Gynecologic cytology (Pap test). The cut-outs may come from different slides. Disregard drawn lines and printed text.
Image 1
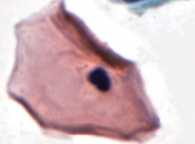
Read as superficial squamous cell(s).
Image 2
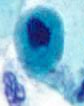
This shows ASC-US.
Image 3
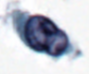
This shows atypical squamous cells, cannot exclude HSIL (ASC-H).
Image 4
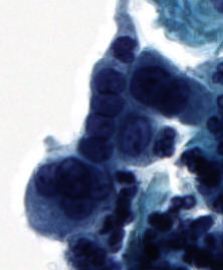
The finding here is high-grade squamous intraepithelial lesion (HSIL).
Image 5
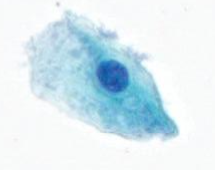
Read as intermediate squamous cell(s).
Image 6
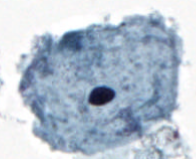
Read as superficial squamous cell(s).
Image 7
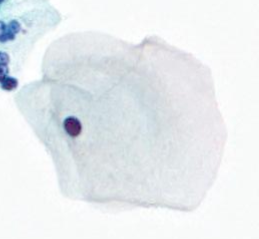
Superficial squamous cell(s).
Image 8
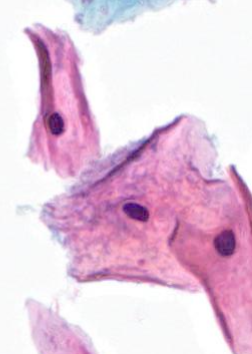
The finding here is superficial squamous cell(s).